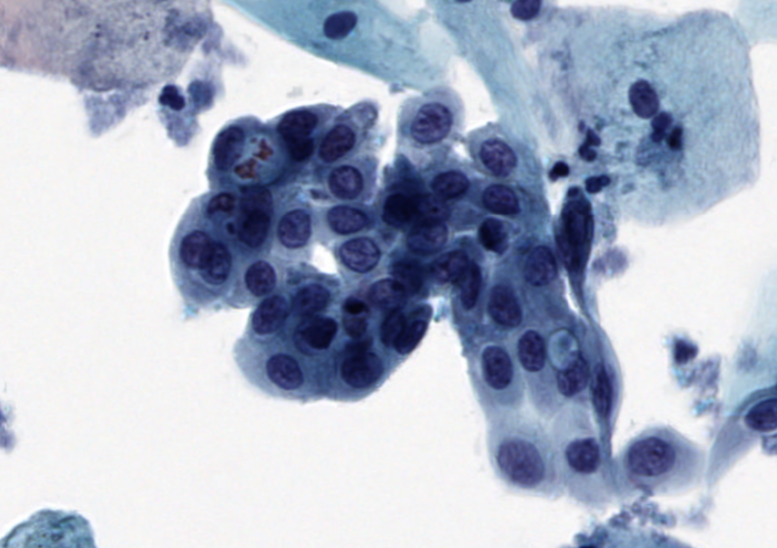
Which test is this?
Pap test, light microscopy.
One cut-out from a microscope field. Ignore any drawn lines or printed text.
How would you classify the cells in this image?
The finding here is squamous metaplasia.